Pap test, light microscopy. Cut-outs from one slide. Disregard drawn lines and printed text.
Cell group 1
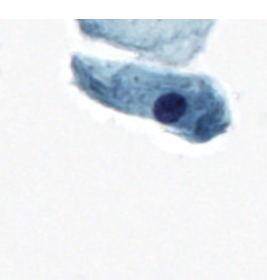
Read as intermediate squamous cell(s).
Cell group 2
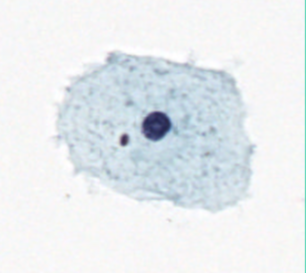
Seen here: intermediate squamous cell(s) (category: normal cellular component).
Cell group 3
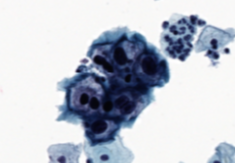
Low-grade squamous intraepithelial lesion (LSIL). Category: epithelial cell abnormality, squamous.
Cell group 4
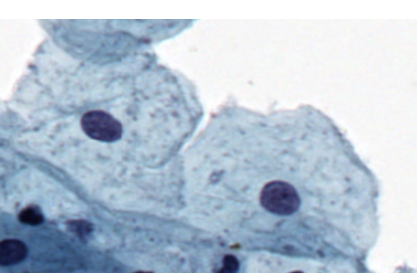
Read as intermediate squamous cell(s).
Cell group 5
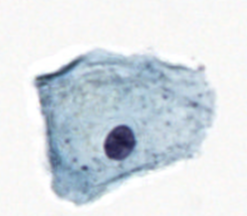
This shows intermediate squamous cell(s).